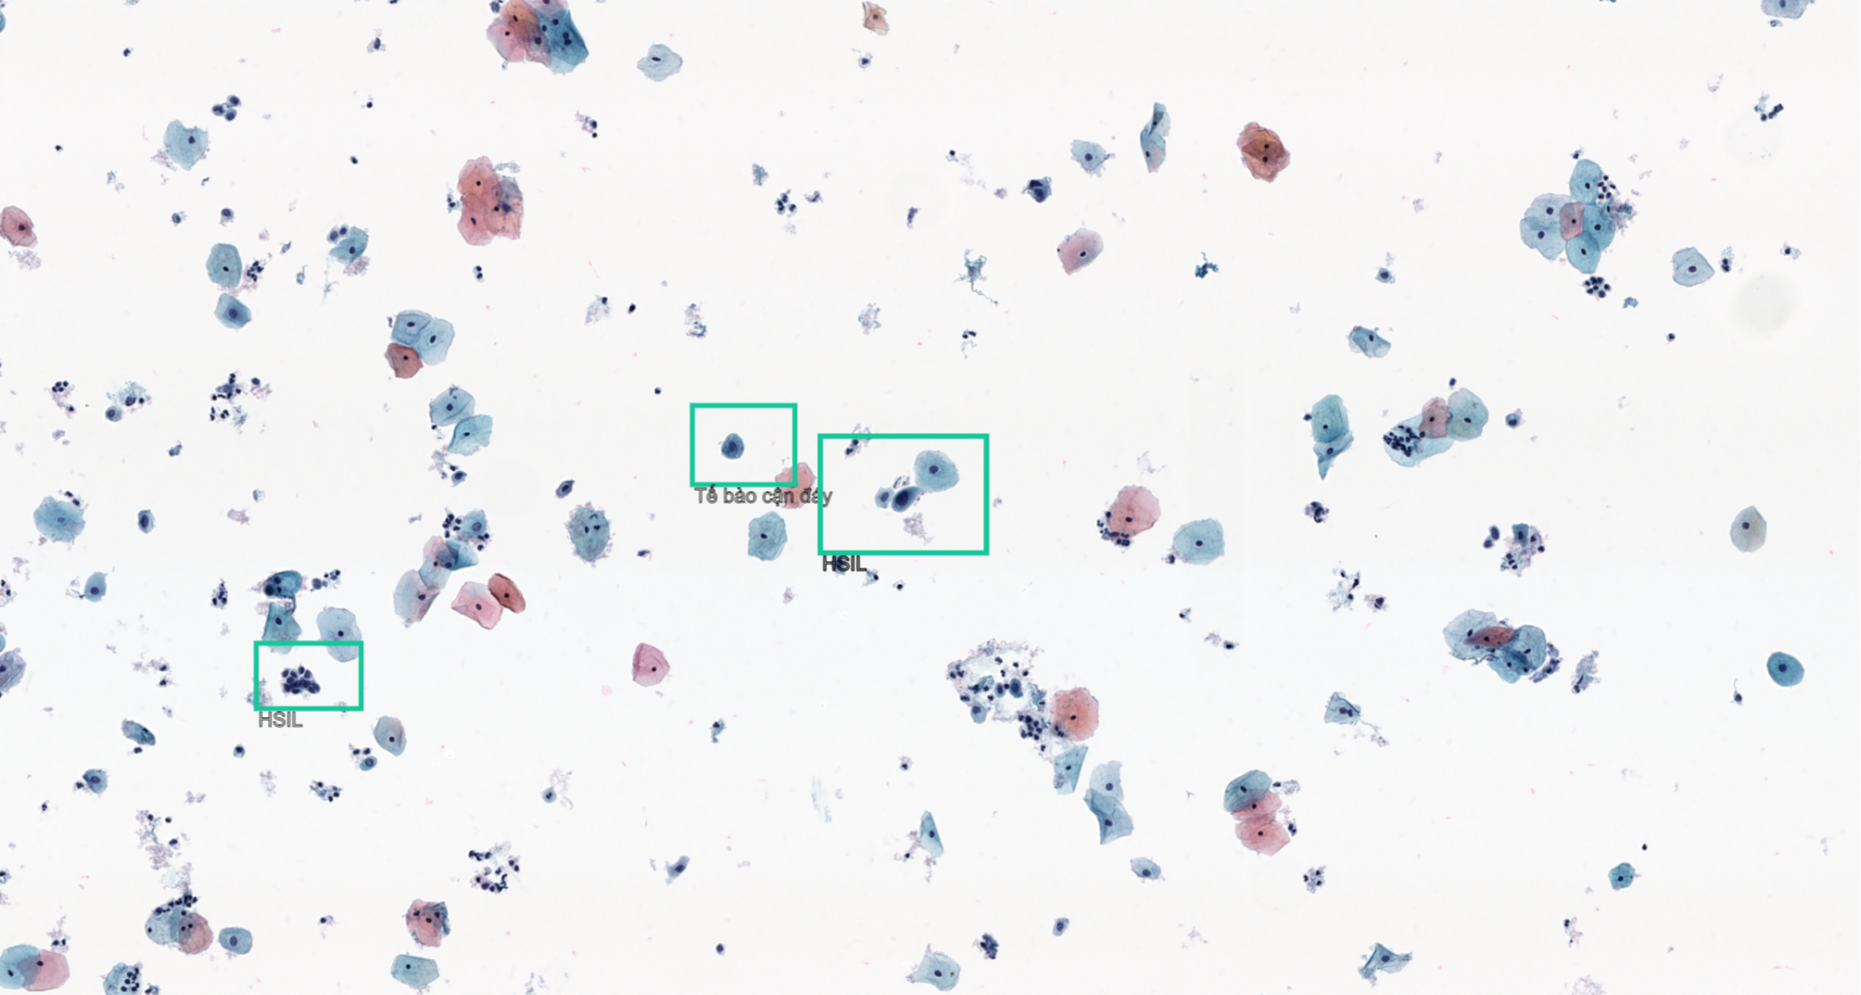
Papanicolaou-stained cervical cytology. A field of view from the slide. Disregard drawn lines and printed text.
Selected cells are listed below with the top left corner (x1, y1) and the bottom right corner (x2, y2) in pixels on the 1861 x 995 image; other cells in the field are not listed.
- x1=257, y1=644, x2=362, y2=709: high-grade squamous intraepithelial lesion (HSIL)
- x1=395, y1=105, x2=657, y2=272: superficial squamous cell(s)
- x1=693, y1=406, x2=795, y2=485: parabasal cell(s)
- x1=821, y1=437, x2=987, y2=553: high-grade squamous intraepithelial lesion (HSIL)
- x1=929, y1=646, x2=1057, y2=747: low-grade squamous intraepithelial lesion (LSIL)